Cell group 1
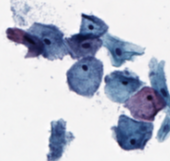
Papanicolaou-stained cervical cytology.
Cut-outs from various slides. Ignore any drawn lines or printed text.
Seen here: Gardnerella vaginalis (shift in flora suggestive of bacterial vaginosis) (category: organism).
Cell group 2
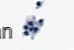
This shows polymorphonuclear neutrophil(s).
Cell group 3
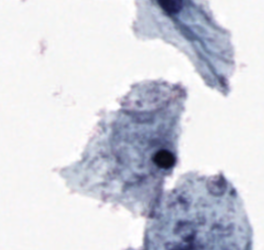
Seen here: superficial squamous cell(s) (category: normal cellular component).
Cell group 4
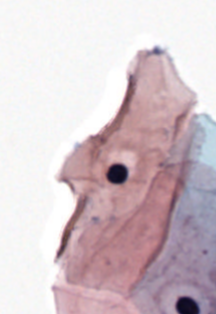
This shows superficial squamous cell(s).
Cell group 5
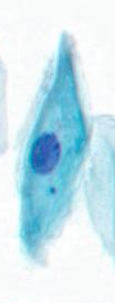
The finding here is squamous metaplasia.